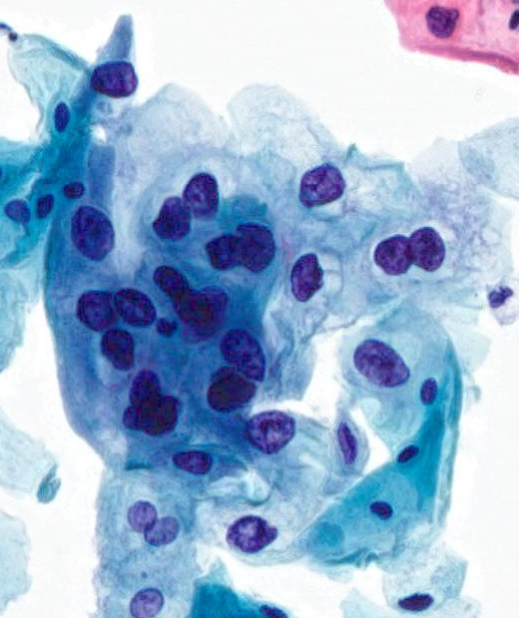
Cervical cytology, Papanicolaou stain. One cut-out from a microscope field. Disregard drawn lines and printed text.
{"finding": "LSIL", "category": "epithelial cell abnormality, squamous"}